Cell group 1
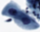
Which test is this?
Cervical Pap test under the microscope.
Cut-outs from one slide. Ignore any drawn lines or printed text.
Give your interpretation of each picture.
The finding here is squamous metaplasia.
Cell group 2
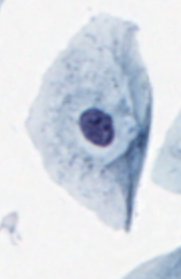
Intermediate squamous cell(s).
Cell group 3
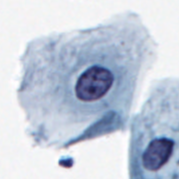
The finding here is intermediate squamous cell(s).